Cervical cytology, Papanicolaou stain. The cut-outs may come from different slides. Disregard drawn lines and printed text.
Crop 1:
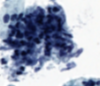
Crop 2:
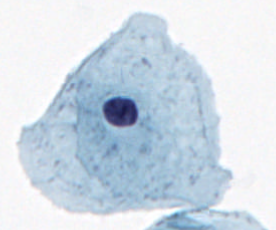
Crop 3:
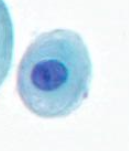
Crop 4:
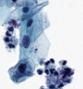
{"crop_1": "neutrophil(s)", "crop_2": "intermediate squamous cell(s)", "crop_3": "intermediate squamous cell(s)", "crop_4": "ASC-US"}